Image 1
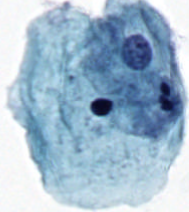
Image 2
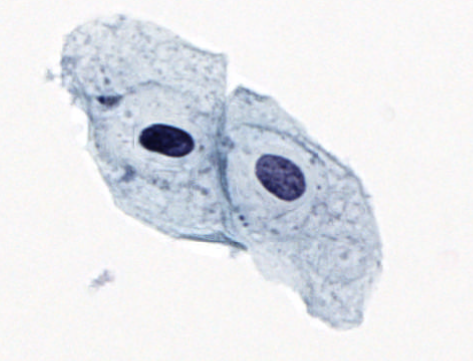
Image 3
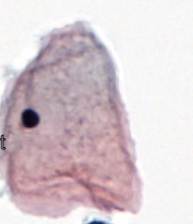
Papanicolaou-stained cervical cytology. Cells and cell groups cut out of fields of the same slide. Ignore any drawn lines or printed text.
{"image_1": "superficial squamous cell(s)", "image_2": "intermediate squamous cell(s)", "image_3": "superficial squamous cell(s)"}